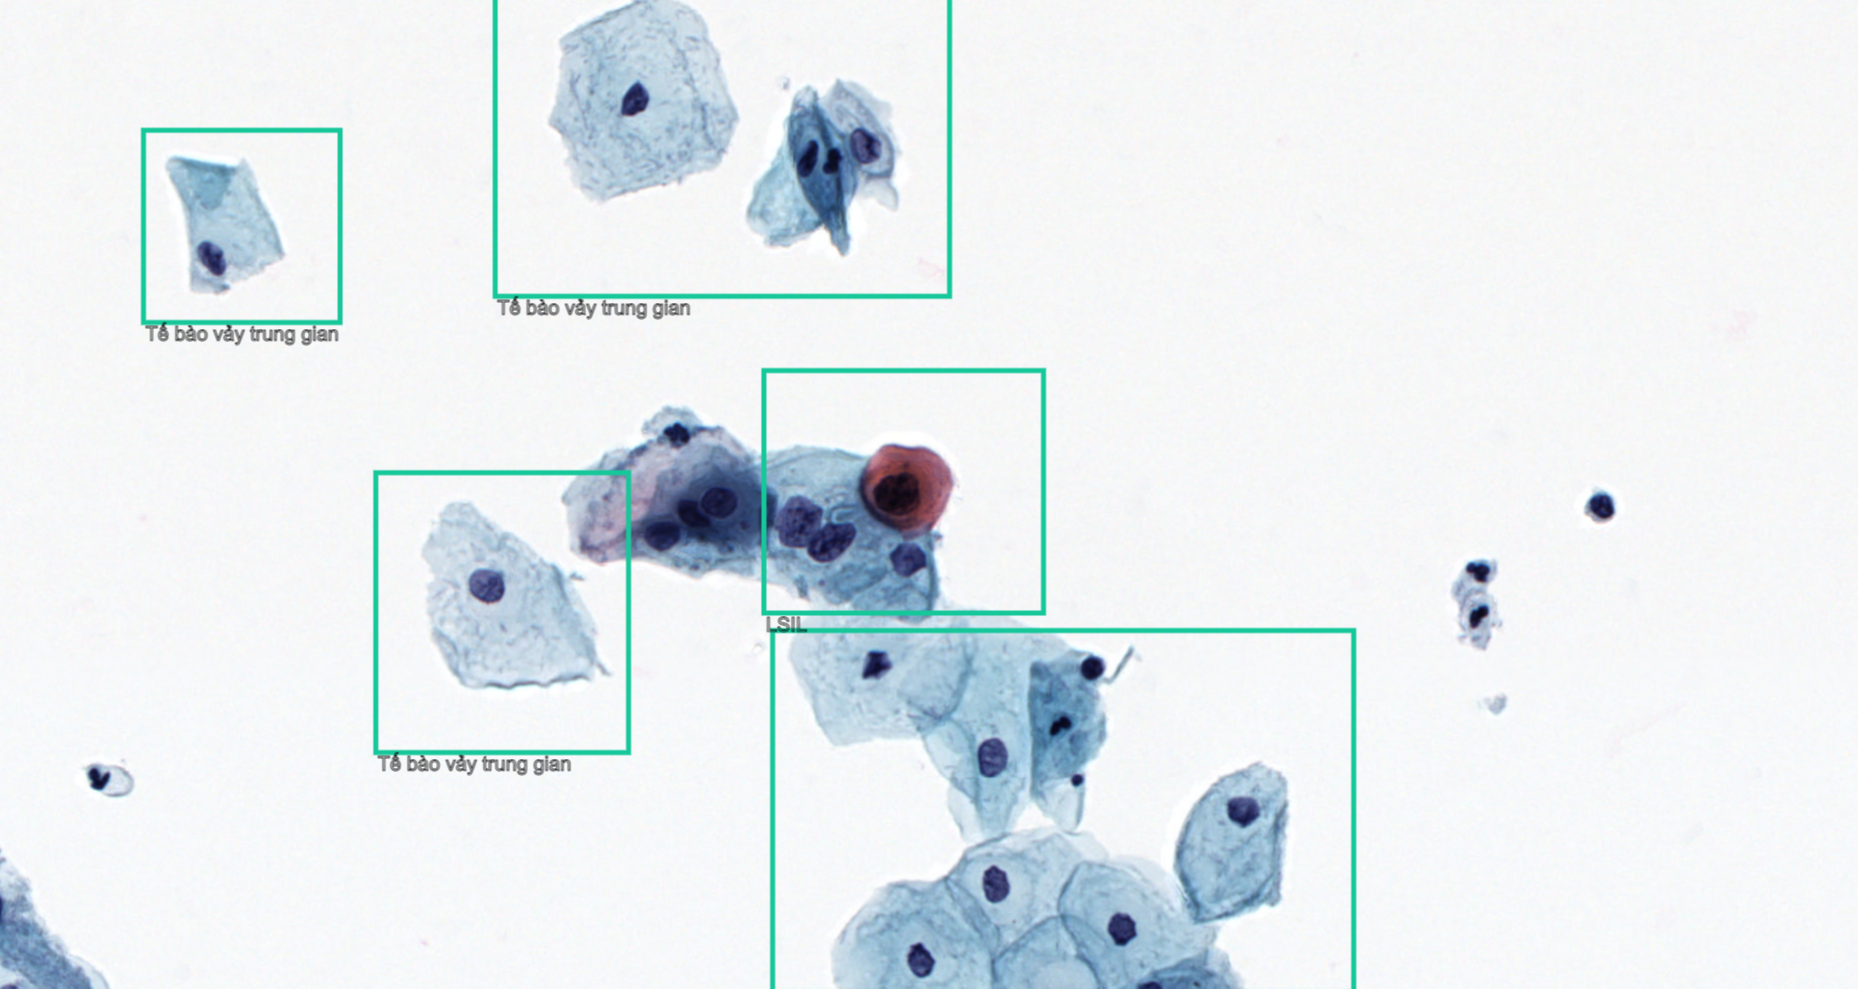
Gynecologic cytology (Pap test).
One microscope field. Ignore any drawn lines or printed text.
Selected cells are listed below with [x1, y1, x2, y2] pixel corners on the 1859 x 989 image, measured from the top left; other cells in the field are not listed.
Polymorphonuclear neutrophil(s) at [50, 729, 137, 808]
Intermediate squamous cell(s) at [144, 131, 341, 323]
Intermediate squamous cell(s) at [376, 473, 629, 753]
Intermediate squamous cell(s) at [496, 0, 950, 297]
LSIL at [764, 371, 1044, 614]
Intermediate squamous cell(s) at [773, 631, 1354, 989]
Polymorphonuclear neutrophil(s) at [1418, 528, 1527, 718]